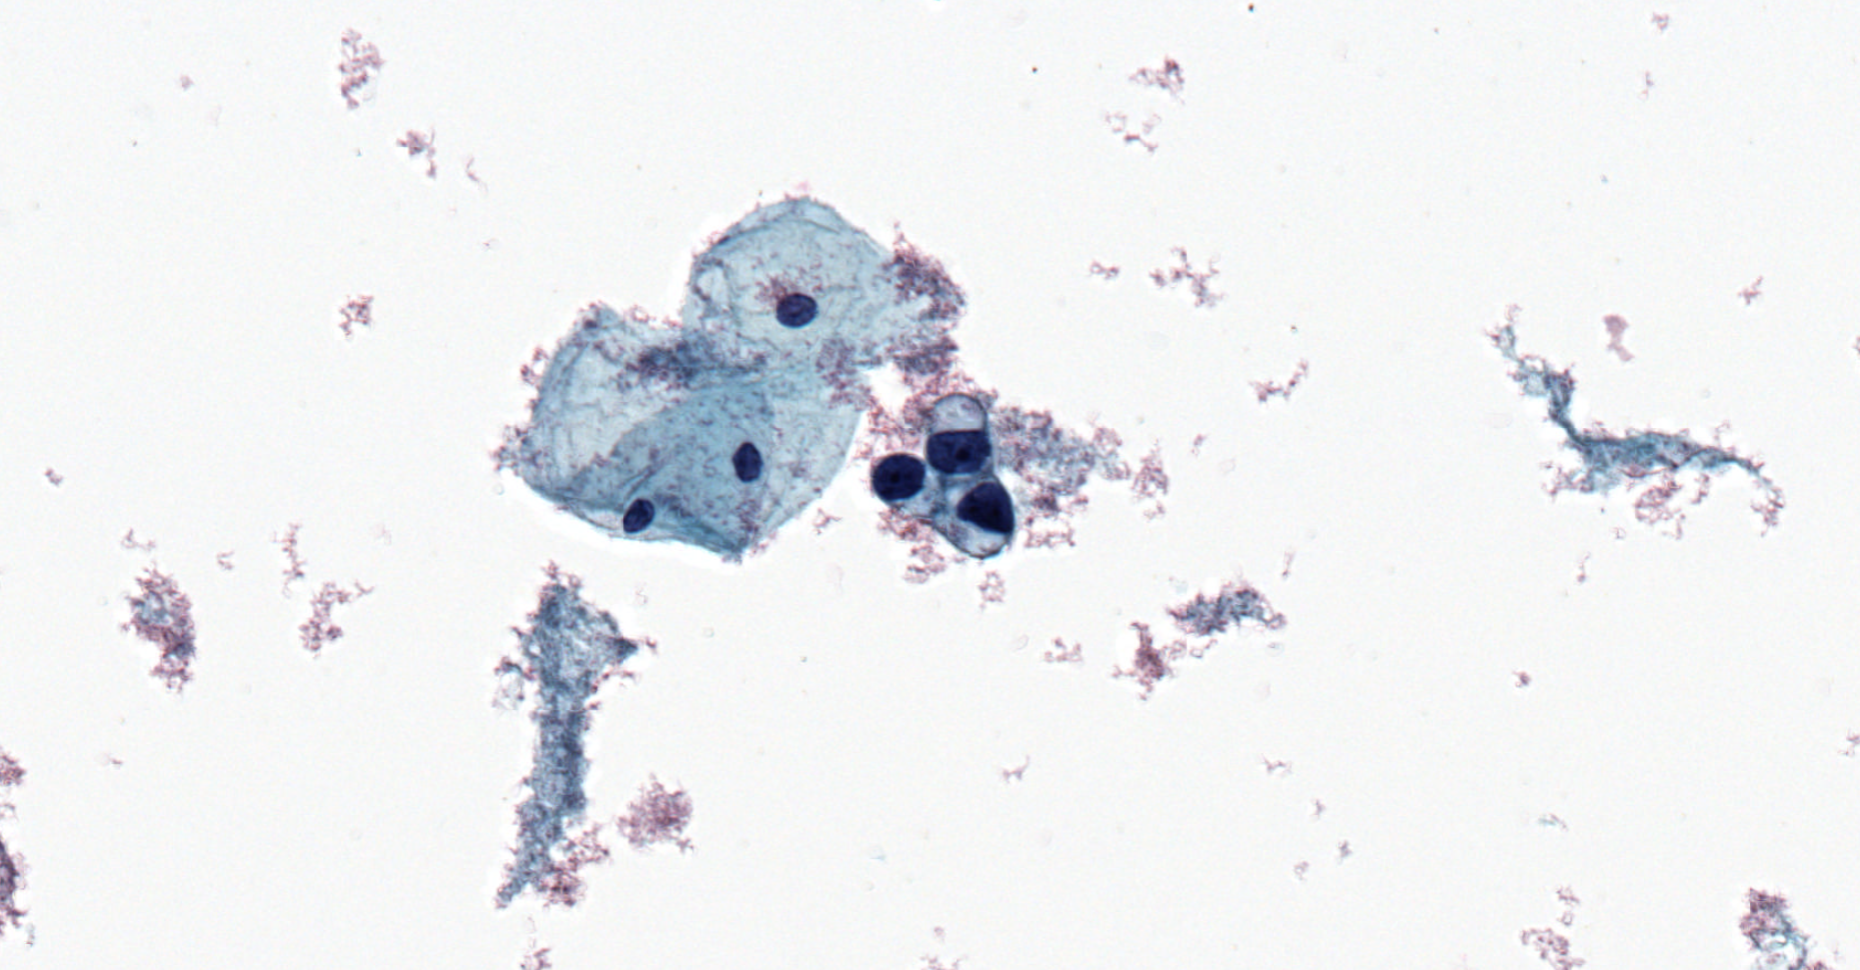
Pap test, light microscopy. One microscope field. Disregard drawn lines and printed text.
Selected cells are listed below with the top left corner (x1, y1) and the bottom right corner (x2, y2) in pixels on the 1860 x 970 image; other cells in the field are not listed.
1. Intermediate squamous cell(s): x1=474, y1=141, x2=872, y2=584
2. Endocervical adenocarcinoma: x1=876, y1=372, x2=1130, y2=619